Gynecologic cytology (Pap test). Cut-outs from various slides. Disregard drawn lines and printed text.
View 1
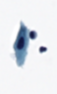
Seen here: endocervical cell(s) (category: normal cellular component).
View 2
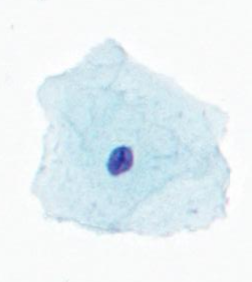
Read as intermediate squamous cell(s).
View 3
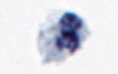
Read as neutrophil(s).
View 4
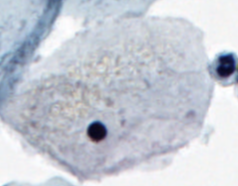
Superficial squamous cell(s).